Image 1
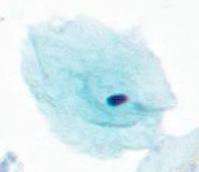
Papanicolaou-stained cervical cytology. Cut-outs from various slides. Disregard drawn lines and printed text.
Finding: superficial squamous cell(s)
Category: normal cellular component
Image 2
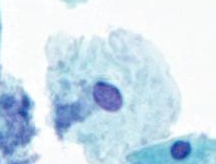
Finding: intermediate squamous cell(s)
Category: normal cellular component
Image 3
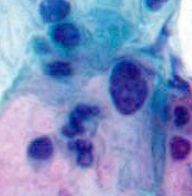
Finding: low-grade squamous intraepithelial lesion (LSIL)
Category: epithelial cell abnormality, squamous
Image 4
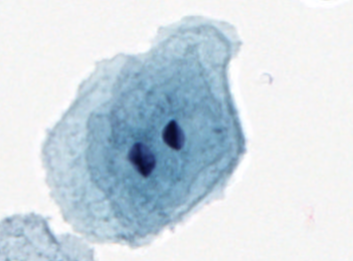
Finding: superficial squamous cell(s)
Category: normal cellular component